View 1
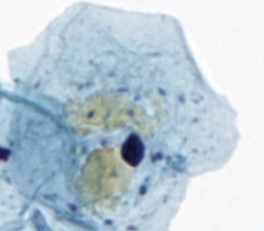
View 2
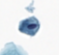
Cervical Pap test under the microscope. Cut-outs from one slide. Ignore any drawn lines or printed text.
View 1: superficial squamous cell(s)
View 2: squamous metaplasia